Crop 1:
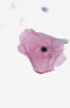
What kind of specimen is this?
Gynecologic cytology (Pap test).
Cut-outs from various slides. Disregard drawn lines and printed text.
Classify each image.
This shows superficial squamous cell(s).
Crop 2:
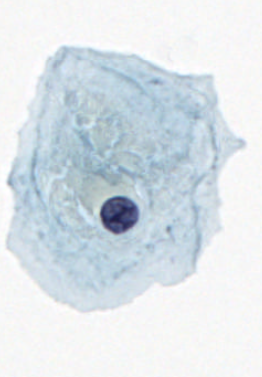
Seen here: intermediate squamous cell(s) (category: normal cellular component).
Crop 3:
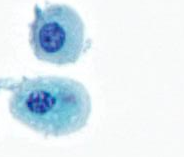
Squamous metaplasia. Category: non-neoplastic finding.
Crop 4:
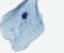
Superficial squamous cell(s). Category: normal cellular component.